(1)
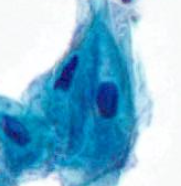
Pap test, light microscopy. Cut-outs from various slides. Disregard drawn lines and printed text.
Seen here: squamous metaplasia (category: non-neoplastic finding).
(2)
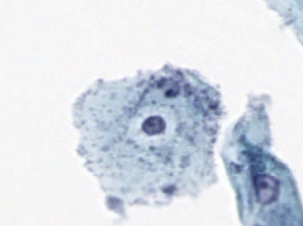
The finding here is squamous cell(s) with a perinuclear halo.
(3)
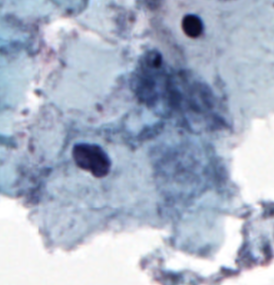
Read as shift in flora suggestive of bacterial vaginosis.
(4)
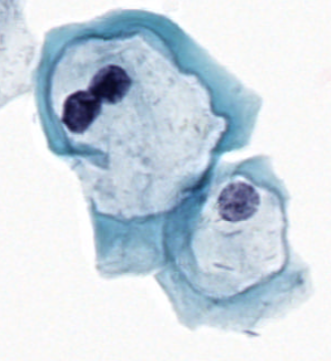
Read as low-grade squamous intraepithelial lesion (LSIL).
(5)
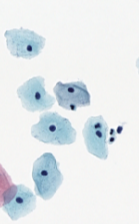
The finding here is intermediate squamous cell(s).